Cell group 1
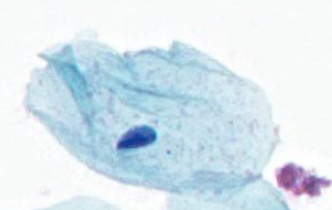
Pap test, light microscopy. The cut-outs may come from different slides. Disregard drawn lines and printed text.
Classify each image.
Intermediate squamous cell(s).
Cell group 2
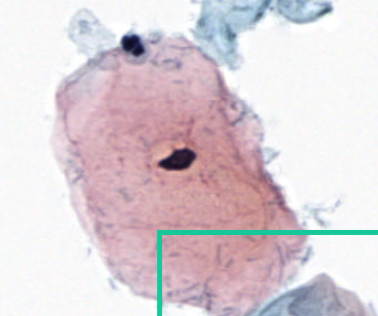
Interpretation: superficial squamous cell(s).
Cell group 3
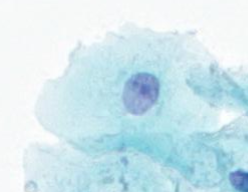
Read as intermediate squamous cell(s).
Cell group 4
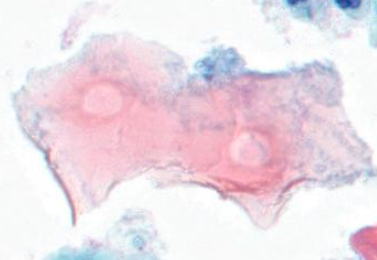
Read as superficial squamous cell(s).
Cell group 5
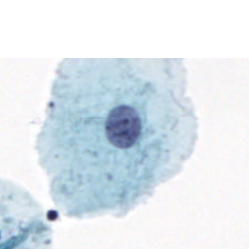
Intermediate squamous cell(s). Category: normal cellular component.
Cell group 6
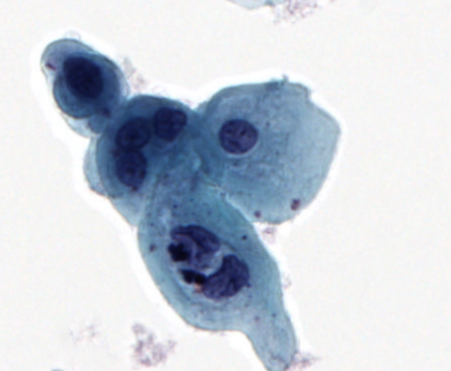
Parabasal cell(s). Category: normal cellular component.
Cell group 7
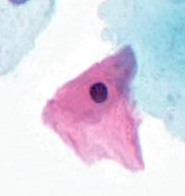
This shows superficial squamous cell(s).
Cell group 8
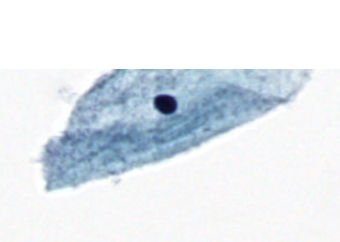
The finding here is superficial squamous cell(s).